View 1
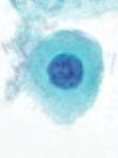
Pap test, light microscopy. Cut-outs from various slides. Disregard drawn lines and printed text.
Finding: squamous metaplasia
Category: non-neoplastic finding
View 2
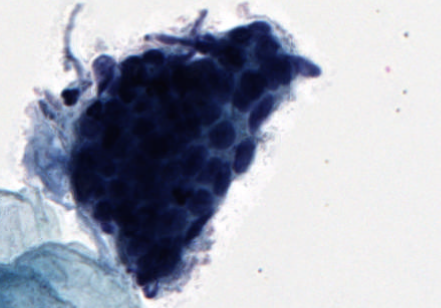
Finding: endocervical glandular cell(s)
Category: normal cellular component
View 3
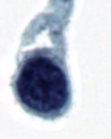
Finding: HSIL
Category: epithelial cell abnormality, squamous